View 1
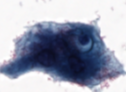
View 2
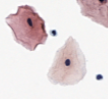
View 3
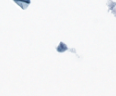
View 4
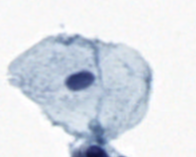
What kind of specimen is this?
Gynecologic cytology (Pap test).
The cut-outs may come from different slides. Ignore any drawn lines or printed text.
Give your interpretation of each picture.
View 1: cellular changes consistent with herpes simplex virus
View 2: superficial squamous cell(s)
View 3: Trichomonas vaginalis
View 4: intermediate squamous cell(s)